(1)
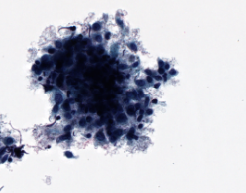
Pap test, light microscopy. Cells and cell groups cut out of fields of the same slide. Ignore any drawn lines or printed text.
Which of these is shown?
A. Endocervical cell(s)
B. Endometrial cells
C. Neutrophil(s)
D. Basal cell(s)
D. Basal cell(s)
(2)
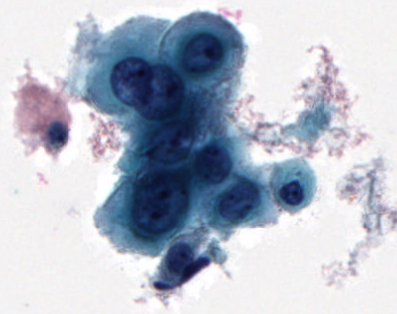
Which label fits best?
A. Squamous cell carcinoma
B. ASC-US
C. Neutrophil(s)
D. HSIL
D. HSIL